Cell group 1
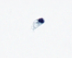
Pap test, light microscopy.
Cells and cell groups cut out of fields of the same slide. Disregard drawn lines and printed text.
Interpretation: neutrophil(s).
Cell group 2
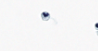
The finding here is neutrophil(s).
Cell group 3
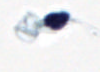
Interpretation: neutrophil(s).
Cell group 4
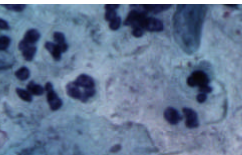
Read as neutrophil(s).
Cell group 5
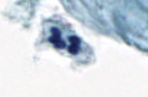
Neutrophil(s).